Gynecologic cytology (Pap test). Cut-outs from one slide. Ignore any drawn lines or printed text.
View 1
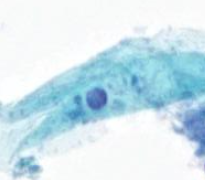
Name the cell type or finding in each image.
Interpretation: superficial squamous cell(s).
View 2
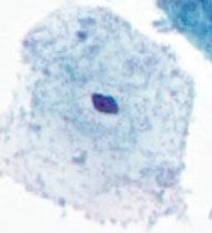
This shows Gardnerella vaginalis (shift in flora suggestive of bacterial vaginosis).
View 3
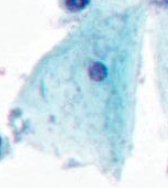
The finding here is superficial squamous cell(s).
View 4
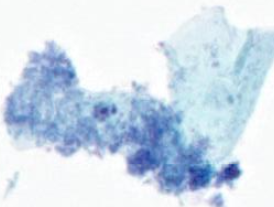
Seen here: Gardnerella vaginalis (shift in flora suggestive of bacterial vaginosis) (category: organism).
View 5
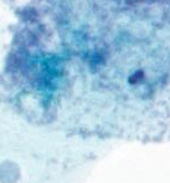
Read as Gardnerella vaginalis (shift in flora suggestive of bacterial vaginosis).
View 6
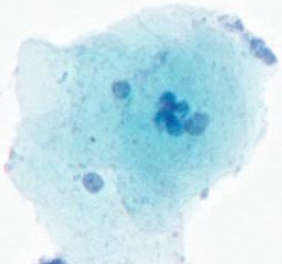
The finding here is superficial squamous cell(s).